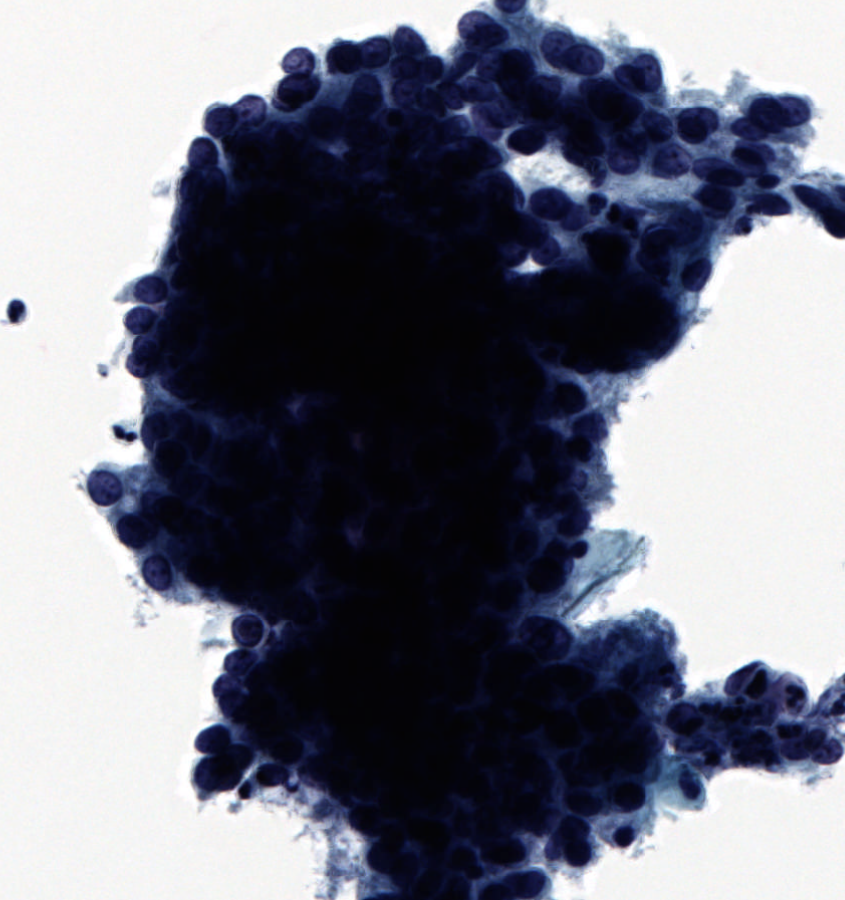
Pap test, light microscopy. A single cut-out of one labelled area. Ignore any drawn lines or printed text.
Finding: ASC-H
Category: epithelial cell abnormality, squamous